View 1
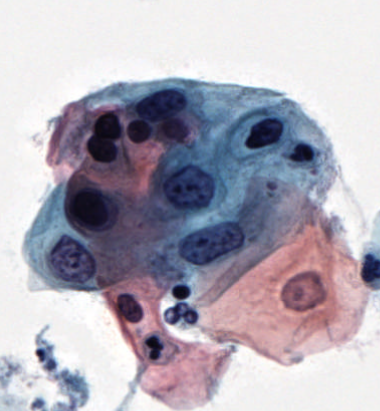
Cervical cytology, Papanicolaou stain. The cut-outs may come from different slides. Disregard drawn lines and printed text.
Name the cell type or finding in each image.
This shows LSIL.
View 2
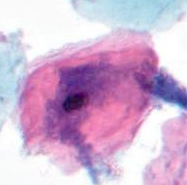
This shows superficial squamous cell(s).
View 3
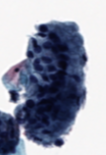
Endocervical cell(s). Category: normal cellular component.
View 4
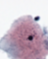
Superficial squamous cell(s).